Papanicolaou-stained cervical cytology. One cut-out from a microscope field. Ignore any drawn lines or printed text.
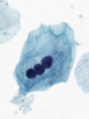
The finding here is LSIL.